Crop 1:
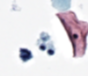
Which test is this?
Cervical cytology, Papanicolaou stain.
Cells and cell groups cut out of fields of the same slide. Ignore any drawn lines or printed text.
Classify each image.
Interpretation: Trichomonas vaginalis.
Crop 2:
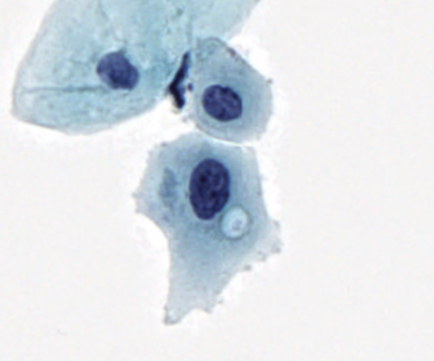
Squamous metaplasia.
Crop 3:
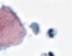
This shows Trichomonas vaginalis.
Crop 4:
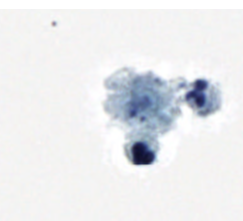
Trichomonas vaginalis. Category: organism.
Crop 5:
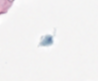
Interpretation: Trichomonas vaginalis.
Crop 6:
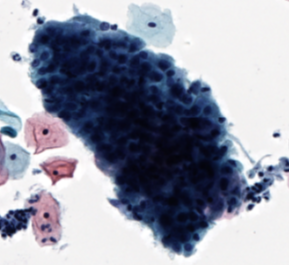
Endocervical cell(s).
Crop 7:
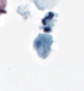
This shows Trichomonas vaginalis.
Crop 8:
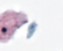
Interpretation: Trichomonas vaginalis.